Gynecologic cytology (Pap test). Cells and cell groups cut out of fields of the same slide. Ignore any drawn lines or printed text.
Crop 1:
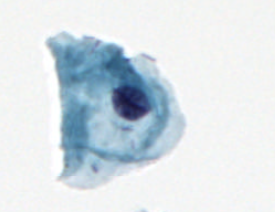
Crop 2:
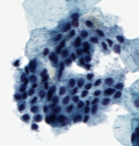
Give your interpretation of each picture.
Crop 1: intermediate squamous cell(s)
Crop 2: endocervical cell(s)